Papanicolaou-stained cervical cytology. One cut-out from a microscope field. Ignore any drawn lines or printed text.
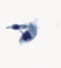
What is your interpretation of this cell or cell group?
This shows endocervical glandular cell(s).